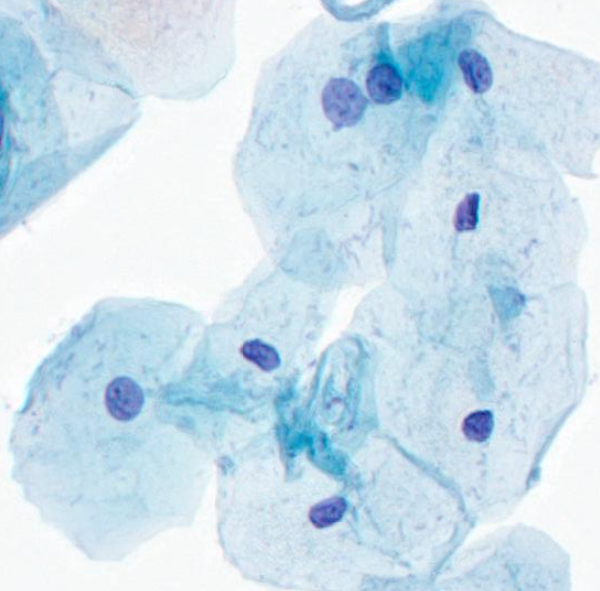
Gynecologic cytology (Pap test).
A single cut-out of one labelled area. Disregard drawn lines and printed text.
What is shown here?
The finding here is intermediate squamous cell(s).